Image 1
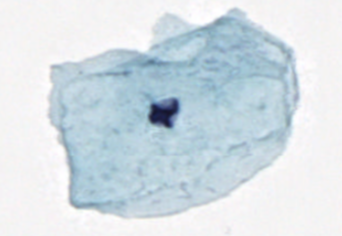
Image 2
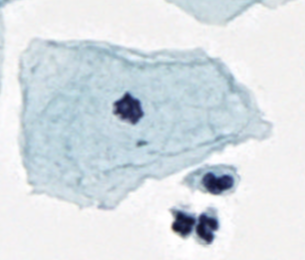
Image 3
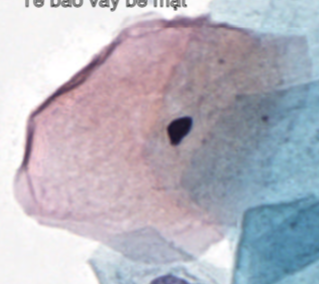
Gynecologic cytology (Pap test).
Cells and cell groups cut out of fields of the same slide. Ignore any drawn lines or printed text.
Image 1: superficial squamous cell(s)
Image 2: superficial squamous cell(s)
Image 3: superficial squamous cell(s)